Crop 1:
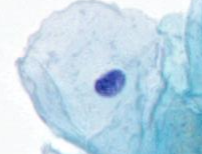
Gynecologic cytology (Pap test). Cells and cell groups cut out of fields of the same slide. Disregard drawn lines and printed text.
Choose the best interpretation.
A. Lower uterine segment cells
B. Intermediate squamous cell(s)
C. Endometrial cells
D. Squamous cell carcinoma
B. Intermediate squamous cell(s)
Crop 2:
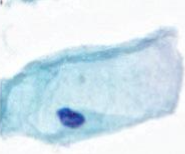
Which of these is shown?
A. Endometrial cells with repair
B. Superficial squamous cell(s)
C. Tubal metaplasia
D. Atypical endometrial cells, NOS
B. Superficial squamous cell(s)
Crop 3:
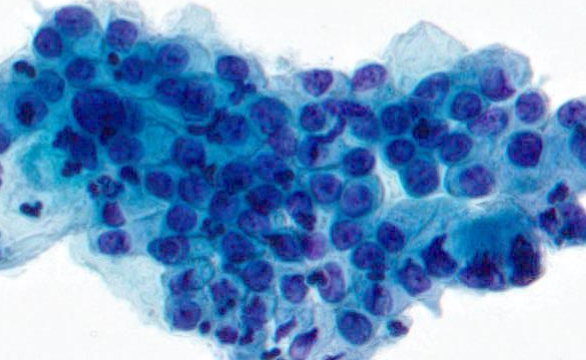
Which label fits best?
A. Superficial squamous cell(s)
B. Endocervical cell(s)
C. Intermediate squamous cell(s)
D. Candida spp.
B. Endocervical cell(s)